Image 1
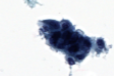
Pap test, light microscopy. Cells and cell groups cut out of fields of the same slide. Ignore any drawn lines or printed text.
Atypical glandular cells, favor neoplastic (AGC-FN).
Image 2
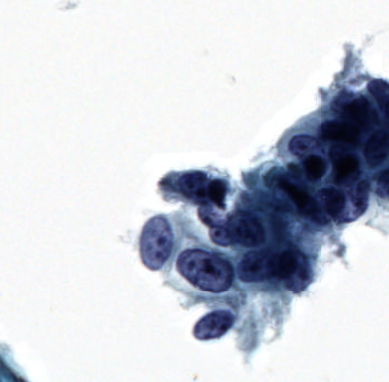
Seen here: atypical glandular cells, favor neoplastic (AGC-FN) (category: epithelial cell abnormality, glandular).
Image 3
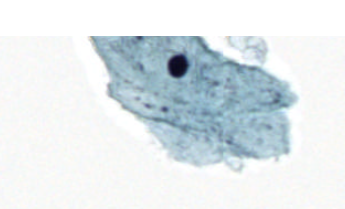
The finding here is superficial squamous cell(s).
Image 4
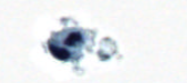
Interpretation: neutrophil(s).
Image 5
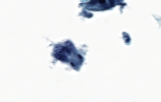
Read as endometrial cells.
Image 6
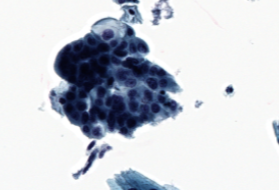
Atypical glandular cells, NOS. Category: epithelial cell abnormality, glandular.